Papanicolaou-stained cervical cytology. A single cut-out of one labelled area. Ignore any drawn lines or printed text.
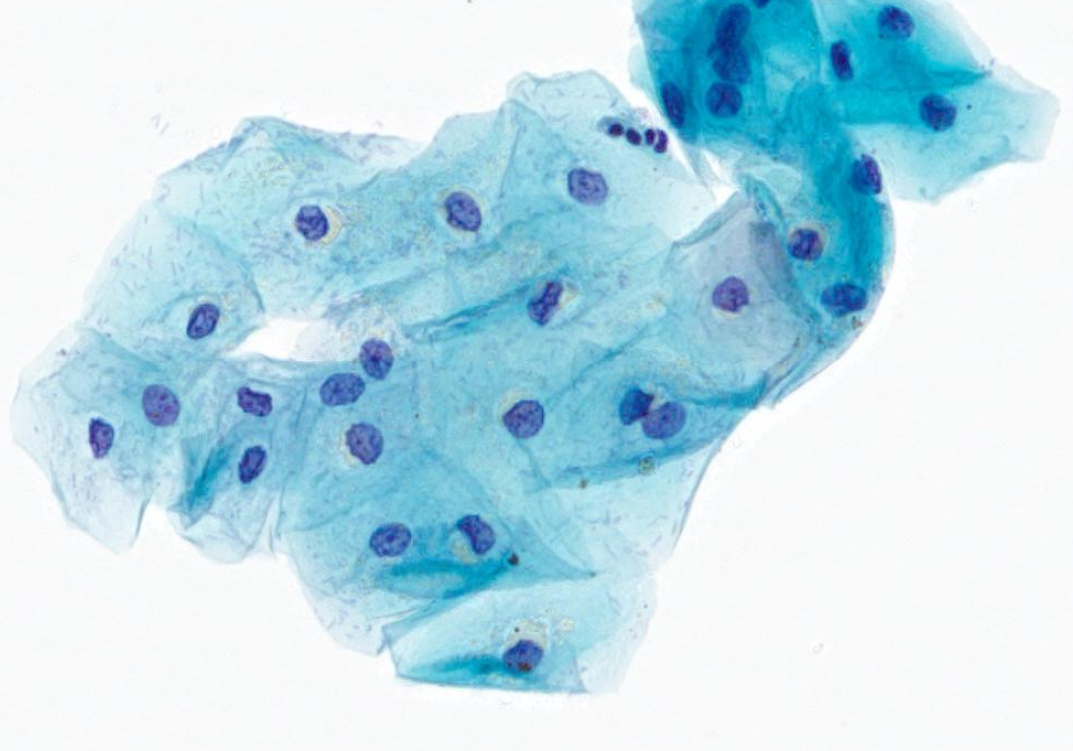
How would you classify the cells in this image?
The finding here is intermediate squamous cell(s).